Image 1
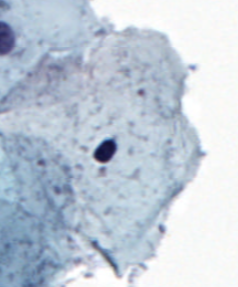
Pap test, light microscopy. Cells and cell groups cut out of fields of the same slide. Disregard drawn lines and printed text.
Finding: intermediate squamous cell(s)
Category: normal cellular component
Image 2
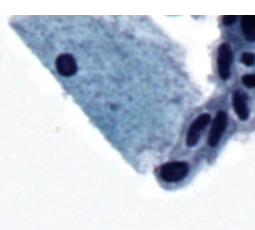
Finding: superficial squamous cell(s)
Category: normal cellular component
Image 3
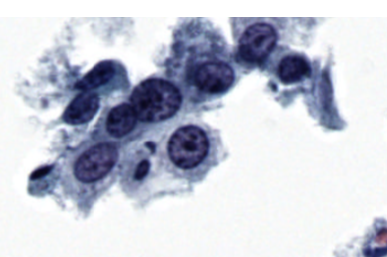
Finding: HSIL
Category: epithelial cell abnormality, squamous
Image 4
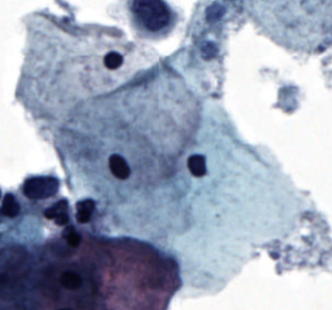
Finding: superficial squamous cell(s)
Category: normal cellular component
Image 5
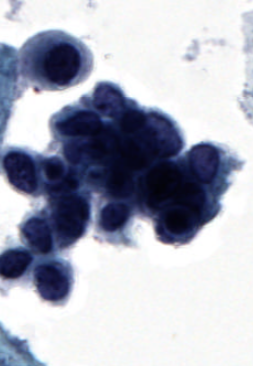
Finding: HSIL
Category: epithelial cell abnormality, squamous
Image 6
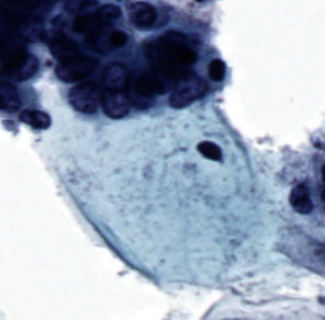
Finding: superficial squamous cell(s)
Category: normal cellular component
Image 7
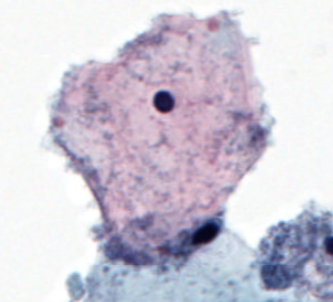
Finding: superficial squamous cell(s)
Category: normal cellular component
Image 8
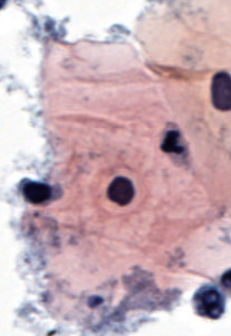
Finding: superficial squamous cell(s)
Category: normal cellular component